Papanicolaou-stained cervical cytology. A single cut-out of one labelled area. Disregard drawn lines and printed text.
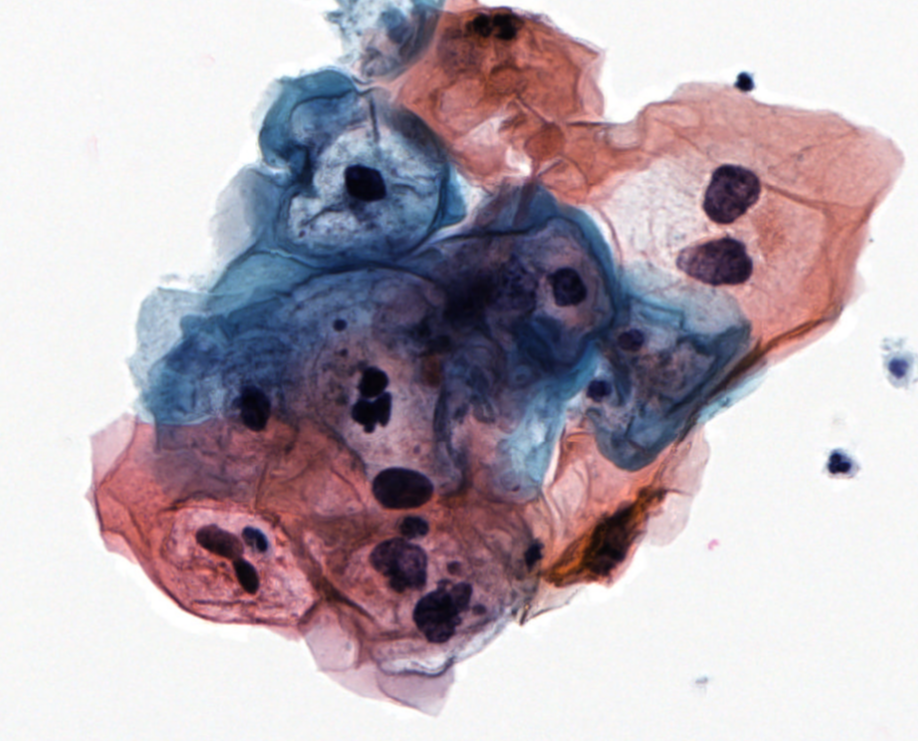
LSIL.